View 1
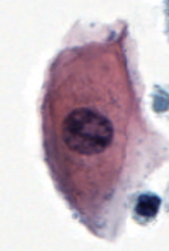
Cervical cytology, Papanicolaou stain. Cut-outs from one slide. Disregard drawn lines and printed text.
This shows keratotic change.
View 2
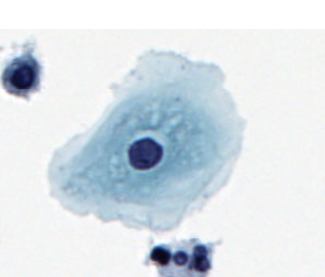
Read as intermediate squamous cell(s).
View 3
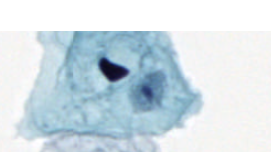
Superficial squamous cell(s). Category: normal cellular component.
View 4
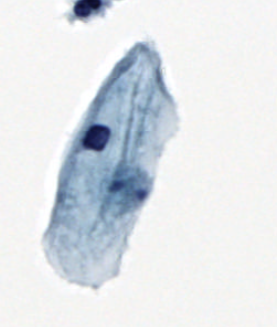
Intermediate squamous cell(s).
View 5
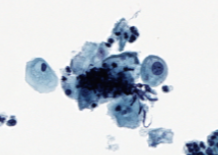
Seen here: parabasal cell(s) (category: normal cellular component).